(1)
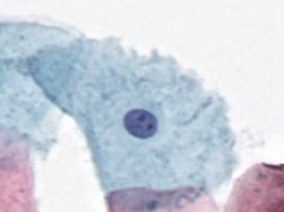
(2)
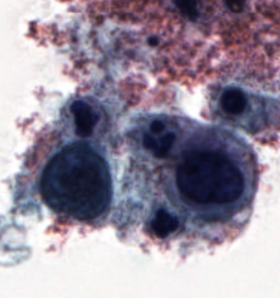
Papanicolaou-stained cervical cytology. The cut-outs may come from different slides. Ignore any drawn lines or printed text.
Image 1: intermediate squamous cell(s)
Image 2: squamous cell carcinoma (SCC)